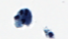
Pap test, light microscopy.
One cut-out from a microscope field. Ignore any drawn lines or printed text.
Finding: polymorphonuclear neutrophil(s)